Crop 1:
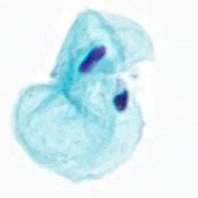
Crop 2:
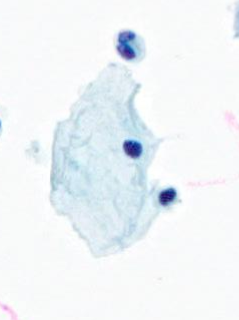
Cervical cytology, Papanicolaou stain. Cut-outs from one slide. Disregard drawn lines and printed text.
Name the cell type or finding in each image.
Crop 1: superficial squamous cell(s)
Crop 2: superficial squamous cell(s)